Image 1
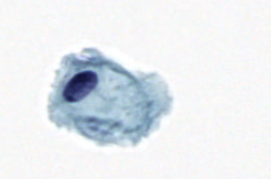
Gynecologic cytology (Pap test).
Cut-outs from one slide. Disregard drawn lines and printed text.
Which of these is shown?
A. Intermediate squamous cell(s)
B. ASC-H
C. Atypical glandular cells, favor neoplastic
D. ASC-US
A. Intermediate squamous cell(s)
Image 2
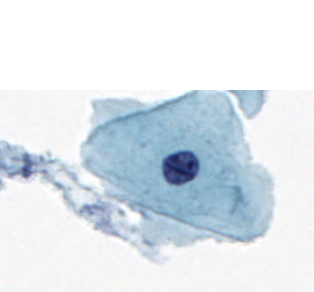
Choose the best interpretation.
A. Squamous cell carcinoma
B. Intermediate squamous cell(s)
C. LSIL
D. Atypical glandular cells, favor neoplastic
B. Intermediate squamous cell(s)
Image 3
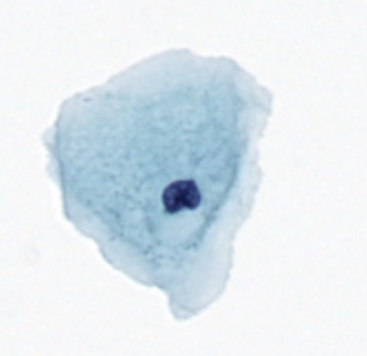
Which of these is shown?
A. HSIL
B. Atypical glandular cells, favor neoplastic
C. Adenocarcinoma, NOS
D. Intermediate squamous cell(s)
D. Intermediate squamous cell(s)